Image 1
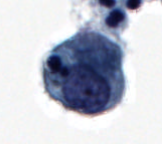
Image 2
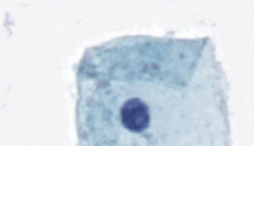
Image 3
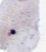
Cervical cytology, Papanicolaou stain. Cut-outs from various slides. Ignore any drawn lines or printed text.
Image 1: high-grade squamous intraepithelial lesion (HSIL)
Image 2: intermediate squamous cell(s)
Image 3: superficial squamous cell(s)